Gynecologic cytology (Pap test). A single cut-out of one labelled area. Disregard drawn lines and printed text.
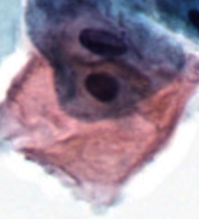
Interpretation: superficial squamous cell(s).